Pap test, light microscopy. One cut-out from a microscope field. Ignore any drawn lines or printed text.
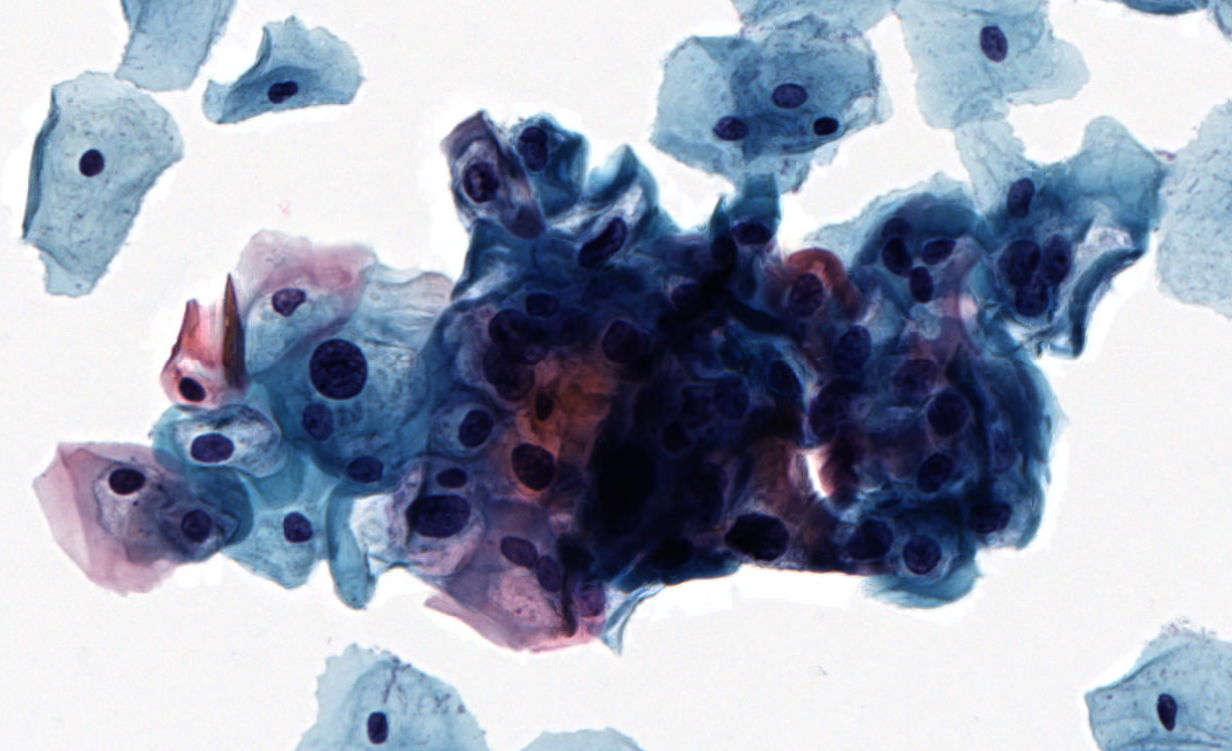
{"finding": "LSIL", "category": "epithelial cell abnormality, squamous"}